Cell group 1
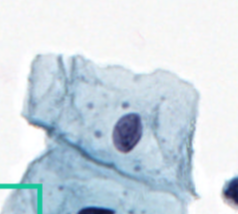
Gynecologic cytology (Pap test).
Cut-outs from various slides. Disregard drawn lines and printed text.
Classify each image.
The finding here is intermediate squamous cell(s).
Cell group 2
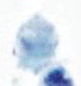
Interpretation: Trichomonas vaginalis.
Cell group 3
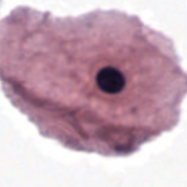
Seen here: superficial squamous cell(s) (category: normal cellular component).
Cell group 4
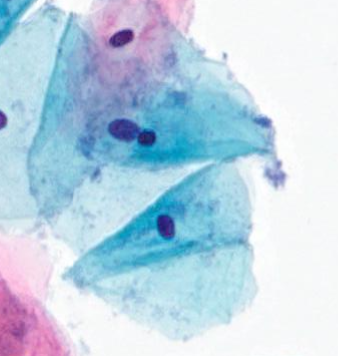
This shows superficial squamous cell(s).
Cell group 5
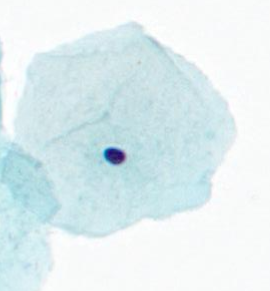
The finding here is superficial squamous cell(s).